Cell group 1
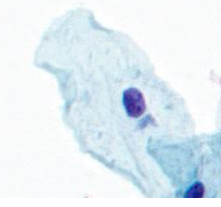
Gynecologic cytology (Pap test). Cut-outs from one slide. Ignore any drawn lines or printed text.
Superficial squamous cell(s).
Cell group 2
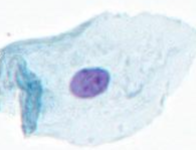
The finding here is intermediate squamous cell(s).